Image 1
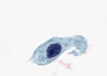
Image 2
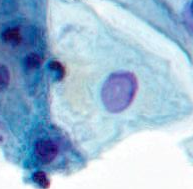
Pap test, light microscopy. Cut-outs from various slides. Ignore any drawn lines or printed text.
Image 1: LSIL
Image 2: intermediate squamous cell(s)